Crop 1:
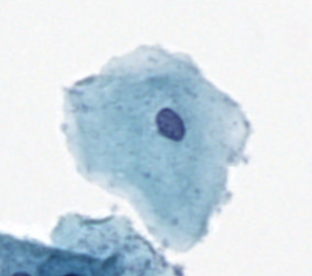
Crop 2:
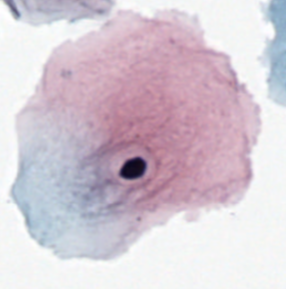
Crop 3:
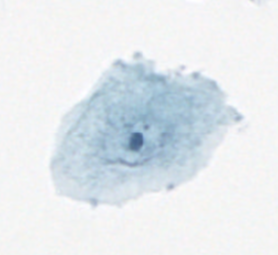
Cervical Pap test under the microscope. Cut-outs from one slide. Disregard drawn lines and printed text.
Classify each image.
Crop 1: intermediate squamous cell(s)
Crop 2: superficial squamous cell(s)
Crop 3: superficial squamous cell(s)